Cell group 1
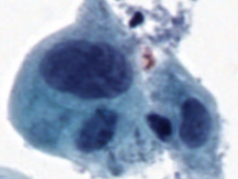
Pap test, light microscopy.
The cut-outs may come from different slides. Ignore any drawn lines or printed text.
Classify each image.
Interpretation: high-grade squamous intraepithelial lesion (HSIL).
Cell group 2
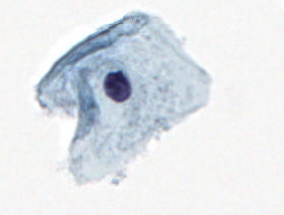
Read as superficial squamous cell(s).
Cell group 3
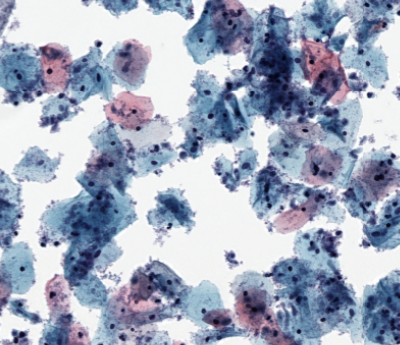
Interpretation: shift in flora suggestive of bacterial vaginosis.
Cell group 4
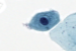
This shows squamous metaplasia.
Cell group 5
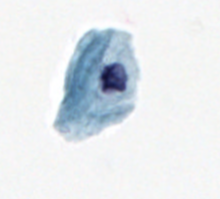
Read as intermediate squamous cell(s).